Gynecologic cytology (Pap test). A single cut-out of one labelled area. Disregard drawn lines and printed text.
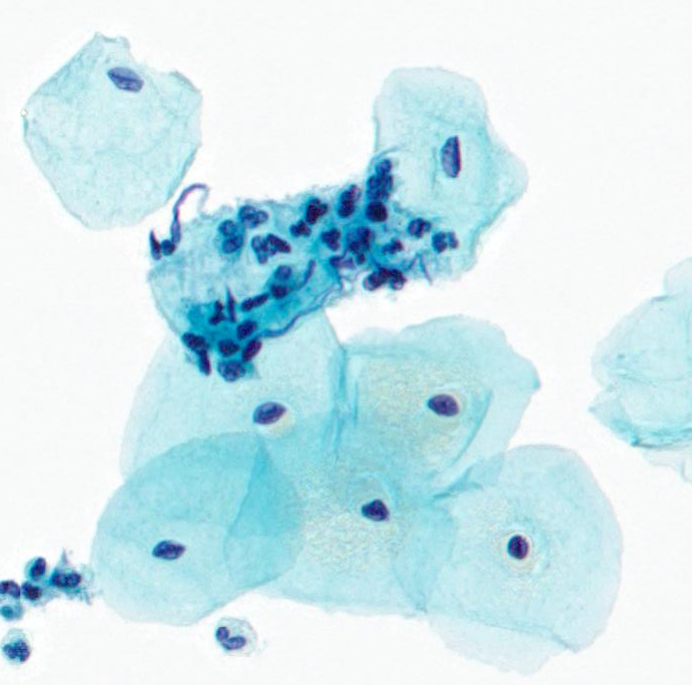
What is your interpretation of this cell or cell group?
This shows intermediate squamous cell(s).